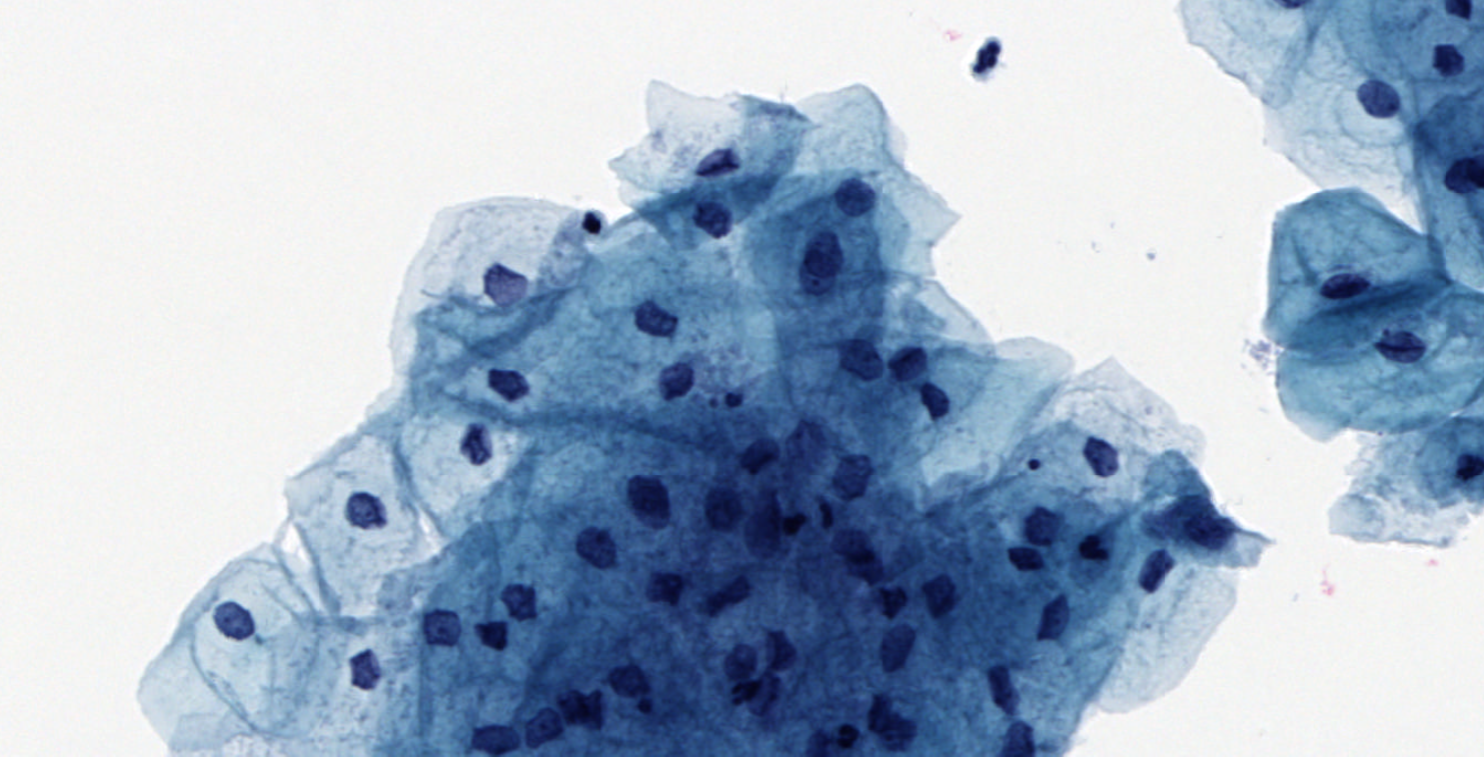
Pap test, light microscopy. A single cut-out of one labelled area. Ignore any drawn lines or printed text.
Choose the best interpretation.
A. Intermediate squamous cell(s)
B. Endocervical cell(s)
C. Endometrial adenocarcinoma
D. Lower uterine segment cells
A. Intermediate squamous cell(s)